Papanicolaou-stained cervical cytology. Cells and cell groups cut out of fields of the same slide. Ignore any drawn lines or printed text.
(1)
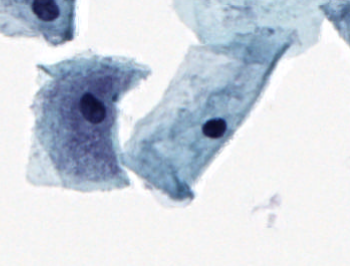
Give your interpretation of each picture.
Gardnerella vaginalis (shift in flora suggestive of bacterial vaginosis).
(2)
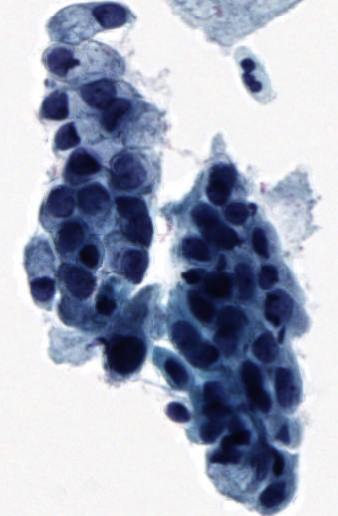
Endocervical glandular cell(s).
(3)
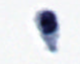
This shows polymorphonuclear neutrophil(s).
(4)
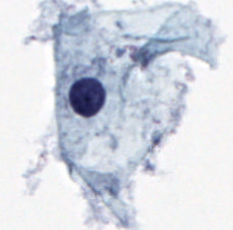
Interpretation: intermediate squamous cell(s).
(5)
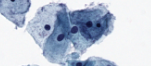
Interpretation: Gardnerella vaginalis (shift in flora suggestive of bacterial vaginosis).